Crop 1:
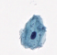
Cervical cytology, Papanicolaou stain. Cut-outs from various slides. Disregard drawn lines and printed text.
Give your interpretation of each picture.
Seen here: intermediate squamous cell(s) (category: normal cellular component).
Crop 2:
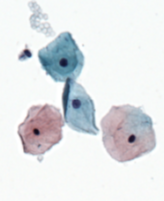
This shows superficial squamous cell(s).
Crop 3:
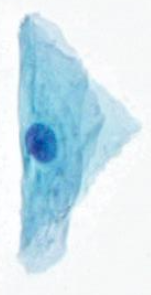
Intermediate squamous cell(s).